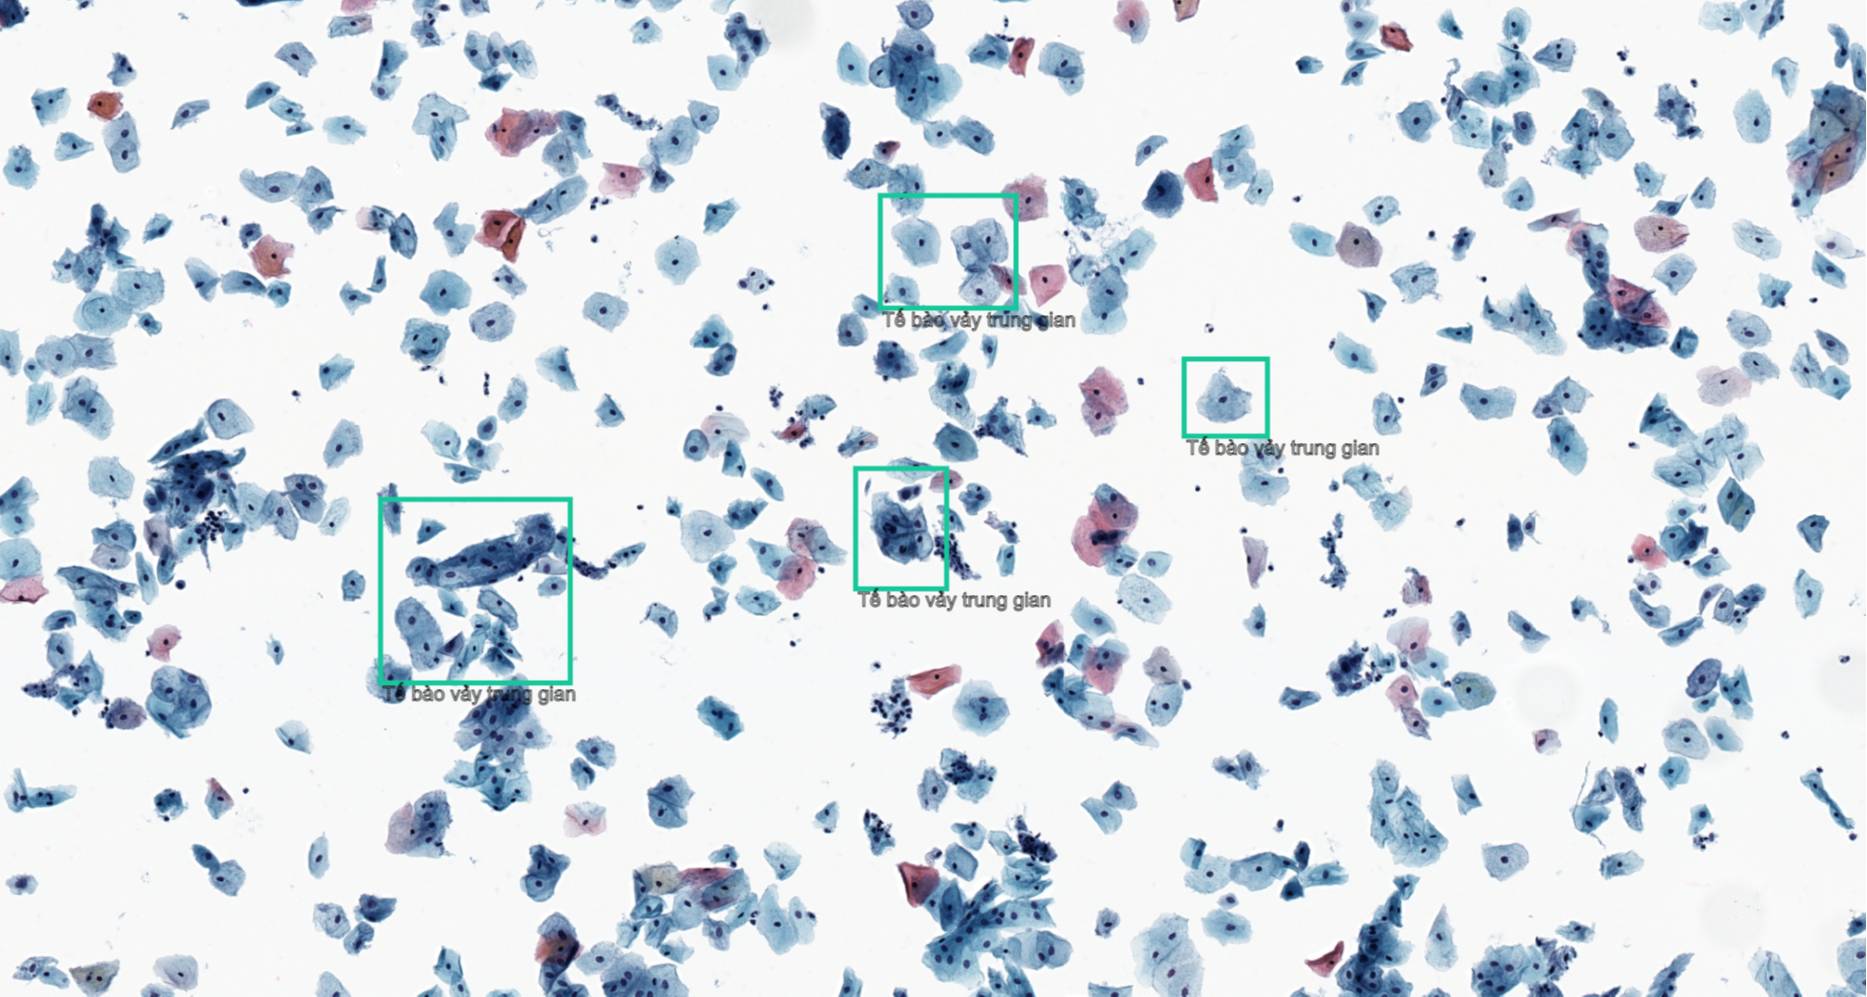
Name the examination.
Pap test, light microscopy.
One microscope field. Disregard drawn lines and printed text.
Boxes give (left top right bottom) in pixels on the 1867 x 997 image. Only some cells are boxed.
1. Superficial squamous cell(s): (241 230 309 287)
2. Intermediate squamous cell(s): (856 469 947 589)
3. Intermediate squamous cell(s): (881 196 1017 309)
4. Superficial squamous cell(s): (892 646 983 708)
5. Superficial squamous cell(s): (1067 360 1137 444)
6. Intermediate squamous cell(s): (1185 360 1268 437)